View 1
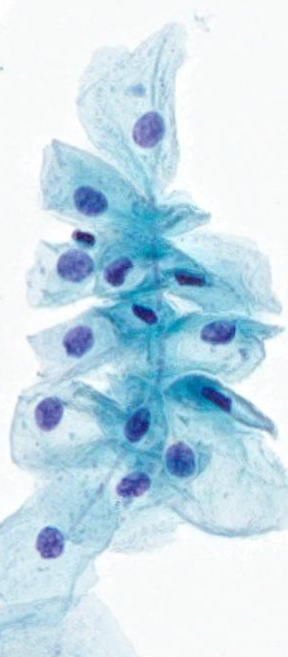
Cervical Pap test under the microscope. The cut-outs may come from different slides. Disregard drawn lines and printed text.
This shows fungal organisms morphologically consistent with Candida spp.
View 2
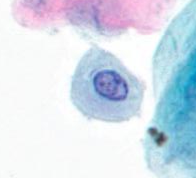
Interpretation: parabasal cell(s).
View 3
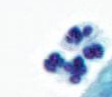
This shows neutrophil(s).
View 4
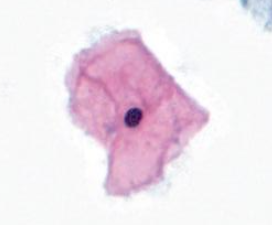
The finding here is superficial squamous cell(s).
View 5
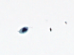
Read as neutrophil(s).